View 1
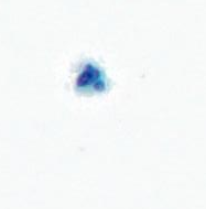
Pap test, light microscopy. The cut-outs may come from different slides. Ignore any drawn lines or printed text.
{"finding": "neutrophil(s)"}
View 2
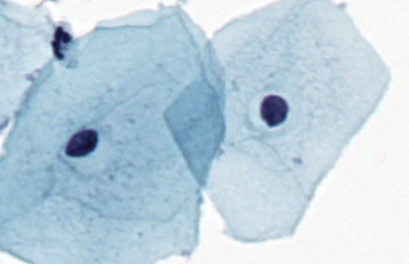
{"finding": "intermediate squamous cell(s)", "category": "normal cellular component"}
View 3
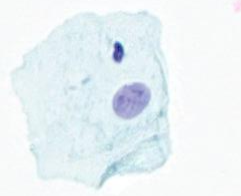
{"finding": "intermediate squamous cell(s)", "category": "normal cellular component"}
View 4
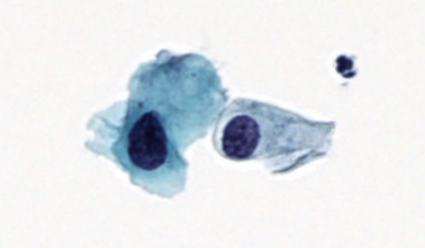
{"finding": "ASC-H", "category": "epithelial cell abnormality, squamous"}
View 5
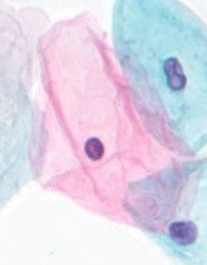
{"finding": "superficial squamous cell(s)", "category": "normal cellular component"}